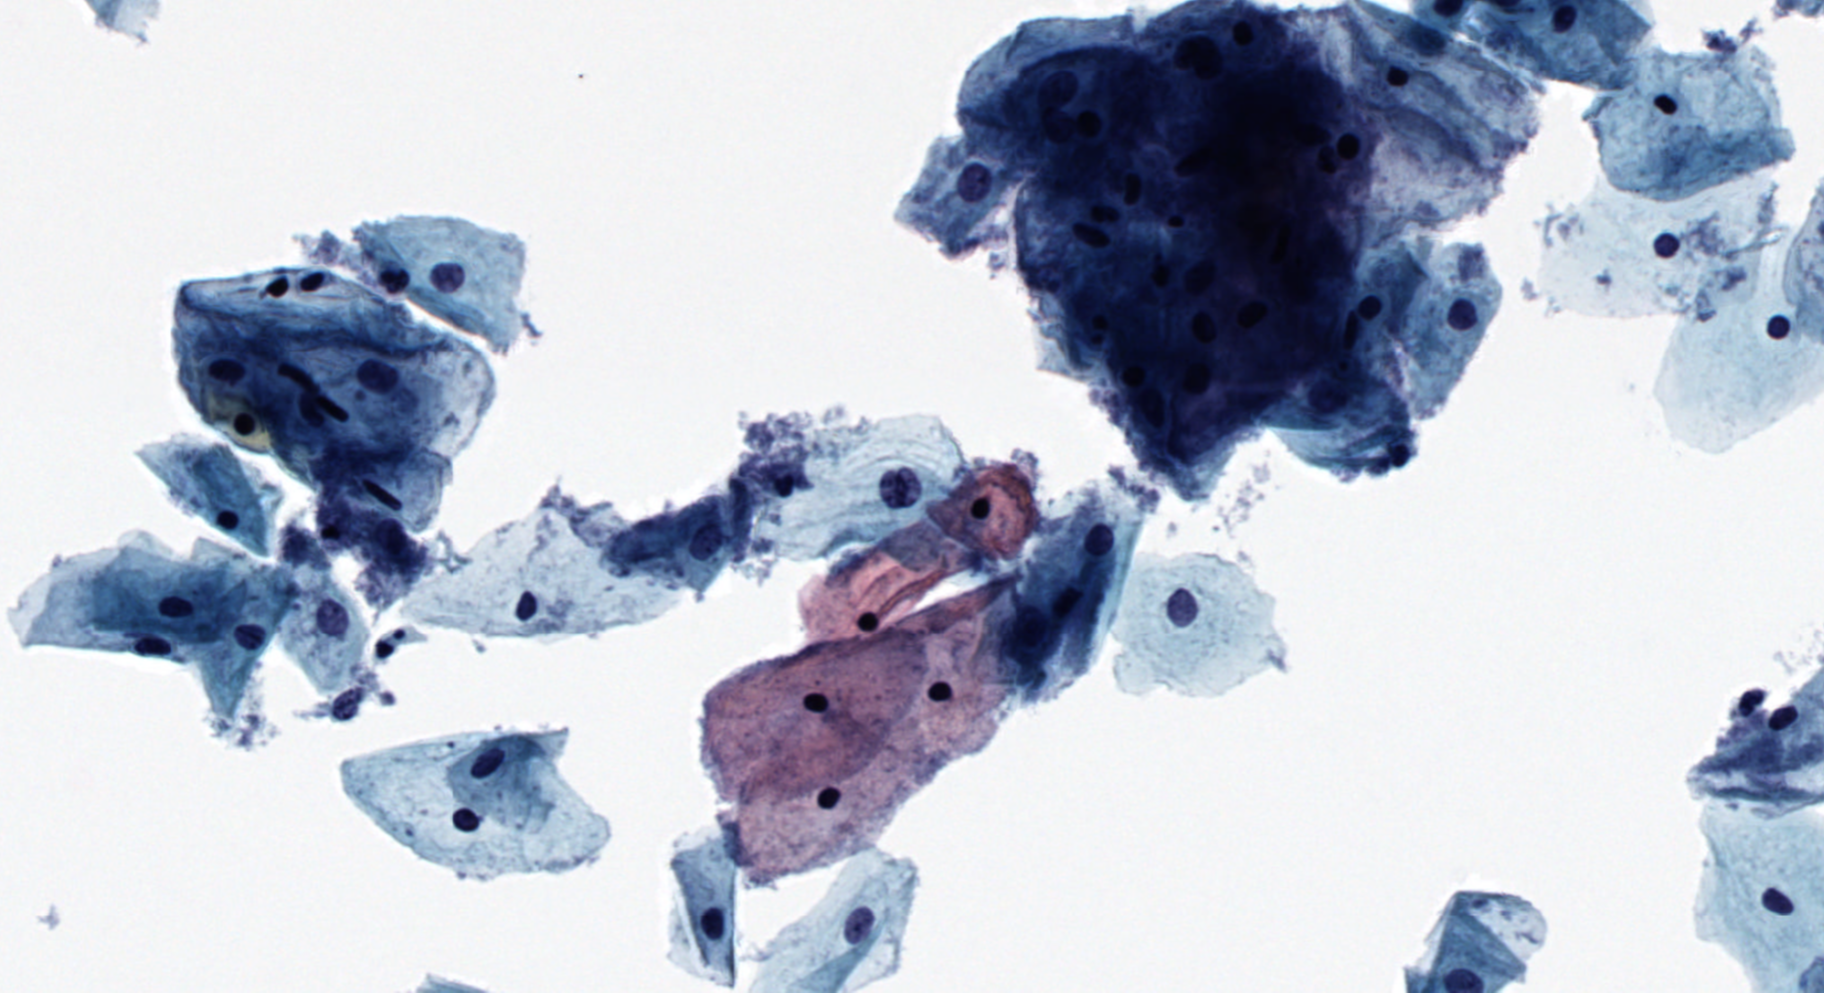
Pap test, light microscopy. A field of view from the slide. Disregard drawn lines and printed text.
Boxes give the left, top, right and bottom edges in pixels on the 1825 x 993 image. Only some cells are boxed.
Superficial squamous cell(s) at left=694, top=624, right=956, bottom=800
Gardnerella vaginalis (shift in flora suggestive of bacterial vaginosis) at left=876, top=23, right=1518, bottom=479